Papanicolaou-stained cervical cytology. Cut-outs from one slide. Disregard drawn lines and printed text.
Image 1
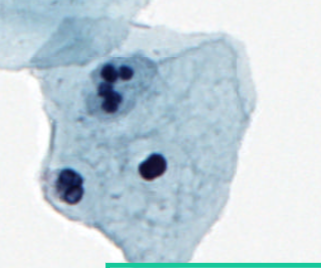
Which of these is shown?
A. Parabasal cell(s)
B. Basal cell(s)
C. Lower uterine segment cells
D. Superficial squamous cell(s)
D. Superficial squamous cell(s)
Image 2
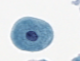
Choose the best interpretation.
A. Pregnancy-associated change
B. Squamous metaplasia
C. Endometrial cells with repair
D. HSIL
B. Squamous metaplasia
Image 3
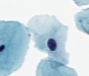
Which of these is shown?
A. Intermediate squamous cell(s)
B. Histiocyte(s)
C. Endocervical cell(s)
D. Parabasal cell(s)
A. Intermediate squamous cell(s)